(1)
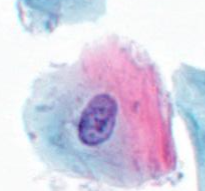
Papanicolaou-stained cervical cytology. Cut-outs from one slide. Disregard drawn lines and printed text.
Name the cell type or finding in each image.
Seen here: ASC-US (category: epithelial cell abnormality, squamous).
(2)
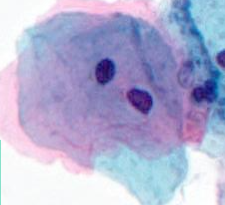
Interpretation: superficial squamous cell(s).
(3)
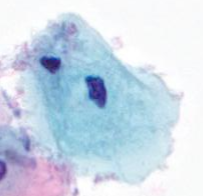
Interpretation: superficial squamous cell(s).
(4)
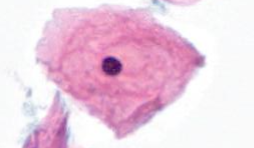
Superficial squamous cell(s). Category: normal cellular component.
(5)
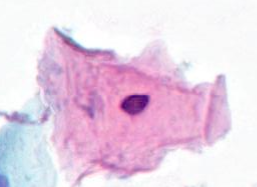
The finding here is superficial squamous cell(s).